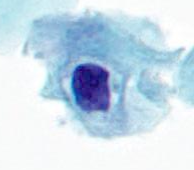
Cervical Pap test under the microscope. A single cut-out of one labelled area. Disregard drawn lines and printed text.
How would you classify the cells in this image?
Seen here: LSIL (category: epithelial cell abnormality, squamous).